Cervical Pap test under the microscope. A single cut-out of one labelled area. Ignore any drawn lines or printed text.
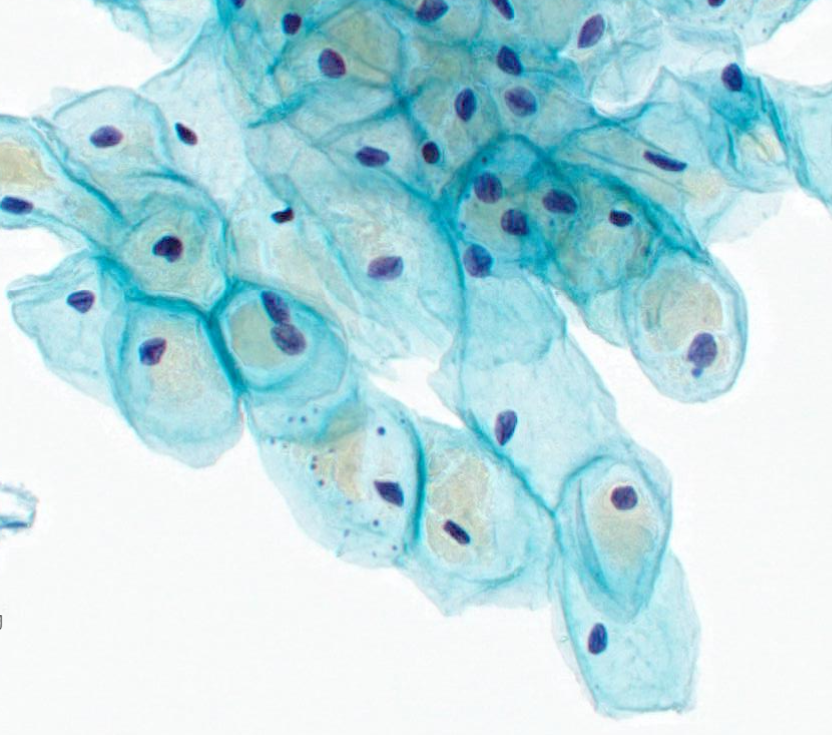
The finding here is intermediate squamous cell(s).